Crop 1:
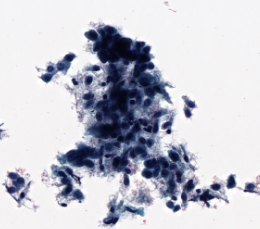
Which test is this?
Cervical cytology, Papanicolaou stain.
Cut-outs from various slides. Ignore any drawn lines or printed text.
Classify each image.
Atypical squamous cells, cannot exclude HSIL (ASC-H). Category: epithelial cell abnormality, squamous.
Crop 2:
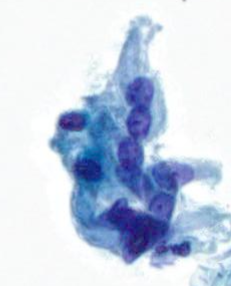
Seen here: endocervical glandular cell(s) (category: normal cellular component).
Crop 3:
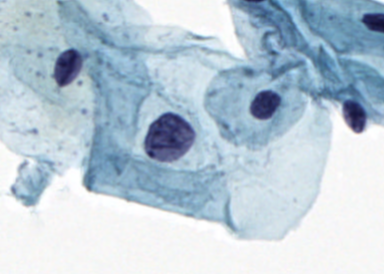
Read as ASC-US.
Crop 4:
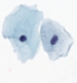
Intermediate squamous cell(s). Category: normal cellular component.
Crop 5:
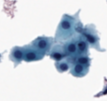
Interpretation: squamous metaplasia.
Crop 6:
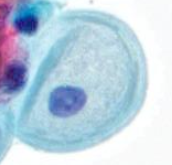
The finding here is intermediate squamous cell(s).